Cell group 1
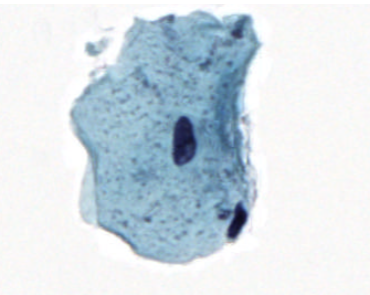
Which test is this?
Pap test, light microscopy.
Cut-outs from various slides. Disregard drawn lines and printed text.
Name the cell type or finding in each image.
Interpretation: intermediate squamous cell(s).
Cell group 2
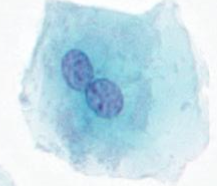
Read as intermediate squamous cell(s).